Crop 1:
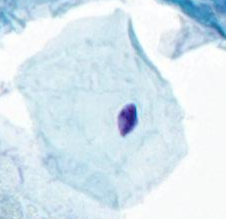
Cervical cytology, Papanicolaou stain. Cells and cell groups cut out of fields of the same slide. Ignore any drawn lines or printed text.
Atypical squamous cells of undetermined significance (ASC-US). Category: epithelial cell abnormality, squamous.
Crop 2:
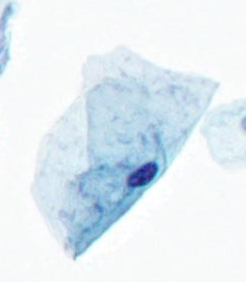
Read as atypical squamous cells of undetermined significance (ASC-US).
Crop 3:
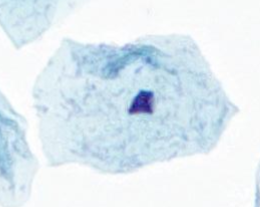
Seen here: atypical squamous cells of undetermined significance (ASC-US) (category: epithelial cell abnormality, squamous).
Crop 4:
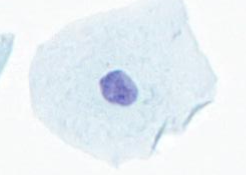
The finding here is atypical squamous cells of undetermined significance (ASC-US).
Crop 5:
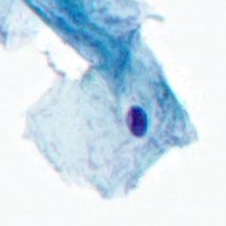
The finding here is atypical squamous cells of undetermined significance (ASC-US).